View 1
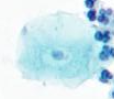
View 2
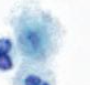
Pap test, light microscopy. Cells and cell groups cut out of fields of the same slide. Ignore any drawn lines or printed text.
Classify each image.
View 1: superficial squamous cell(s)
View 2: Trichomonas vaginalis